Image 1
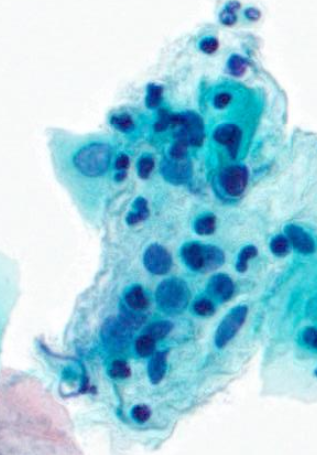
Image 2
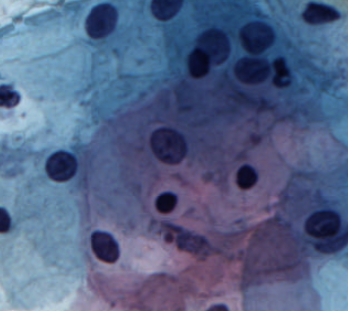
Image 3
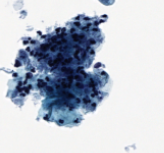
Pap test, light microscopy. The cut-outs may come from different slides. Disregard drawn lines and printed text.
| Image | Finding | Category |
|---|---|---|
| 1 | low-grade squamous intraepithelial lesion (LSIL) | epithelial cell abnormality, squamous |
| 2 | intermediate squamous cell(s) | normal cellular component |
| 3 | polymorphonuclear neutrophil(s) | - |